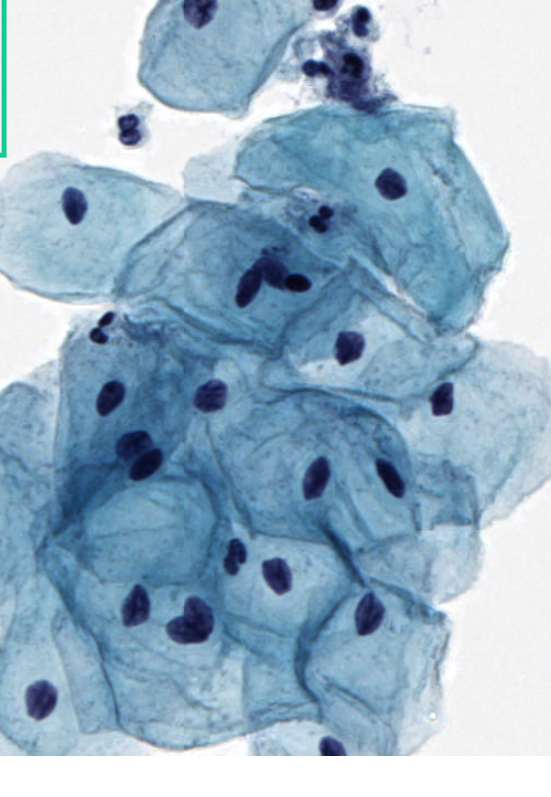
Pap test, light microscopy.
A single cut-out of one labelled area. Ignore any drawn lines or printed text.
Read as intermediate squamous cell(s).